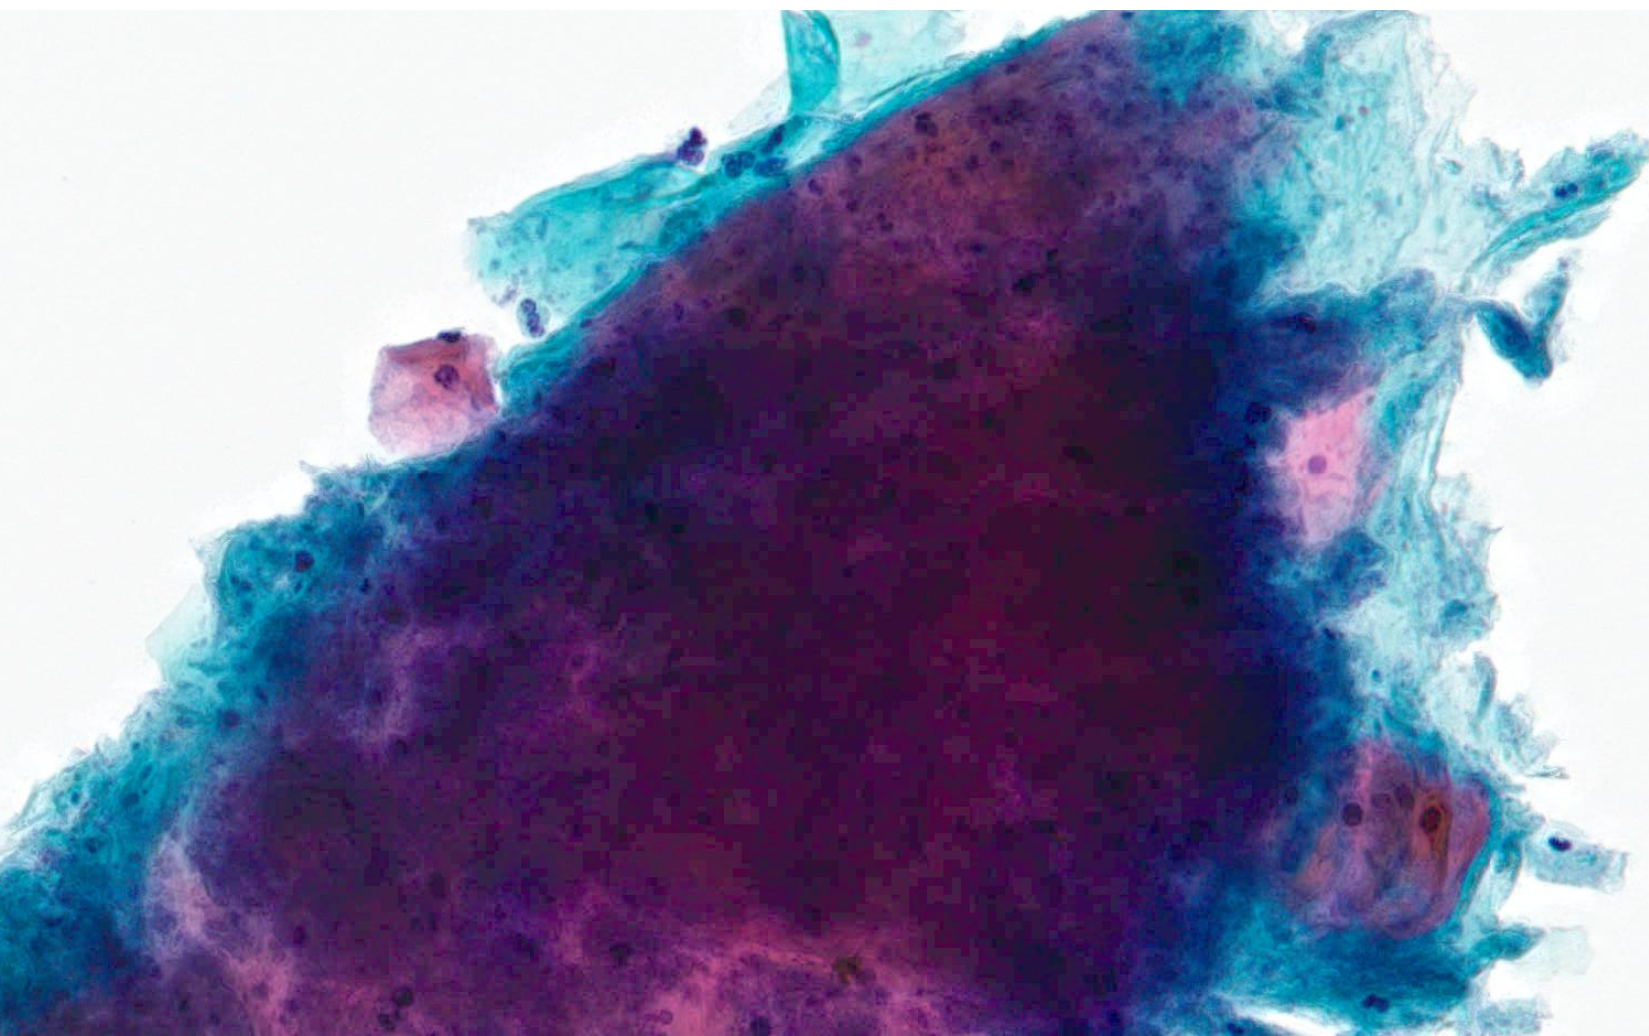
Cervical cytology, Papanicolaou stain.
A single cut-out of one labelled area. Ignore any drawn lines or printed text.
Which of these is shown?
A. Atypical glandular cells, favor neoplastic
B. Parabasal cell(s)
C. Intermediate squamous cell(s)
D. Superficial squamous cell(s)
D. Superficial squamous cell(s)